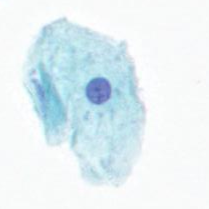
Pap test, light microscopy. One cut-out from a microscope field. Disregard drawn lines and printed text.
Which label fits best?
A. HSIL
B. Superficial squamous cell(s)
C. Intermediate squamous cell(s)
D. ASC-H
C. Intermediate squamous cell(s)